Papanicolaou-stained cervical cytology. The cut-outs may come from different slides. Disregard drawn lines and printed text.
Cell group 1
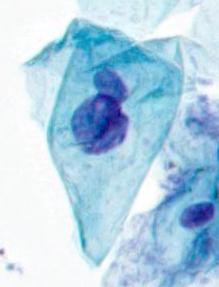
Finding: LSIL
Category: epithelial cell abnormality, squamous
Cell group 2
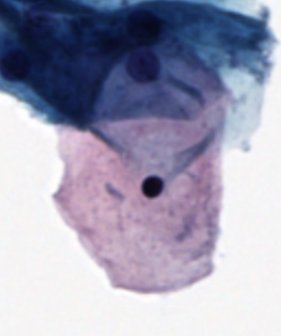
Finding: superficial squamous cell(s)
Category: normal cellular component
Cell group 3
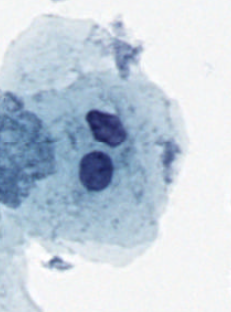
Finding: intermediate squamous cell(s)
Category: normal cellular component
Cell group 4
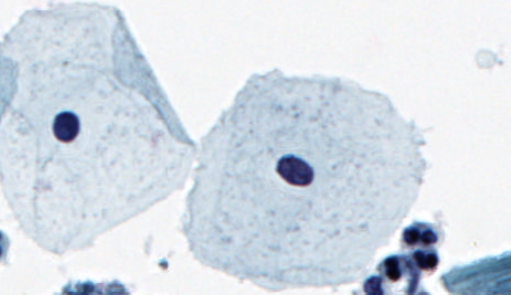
Finding: intermediate squamous cell(s)
Category: normal cellular component